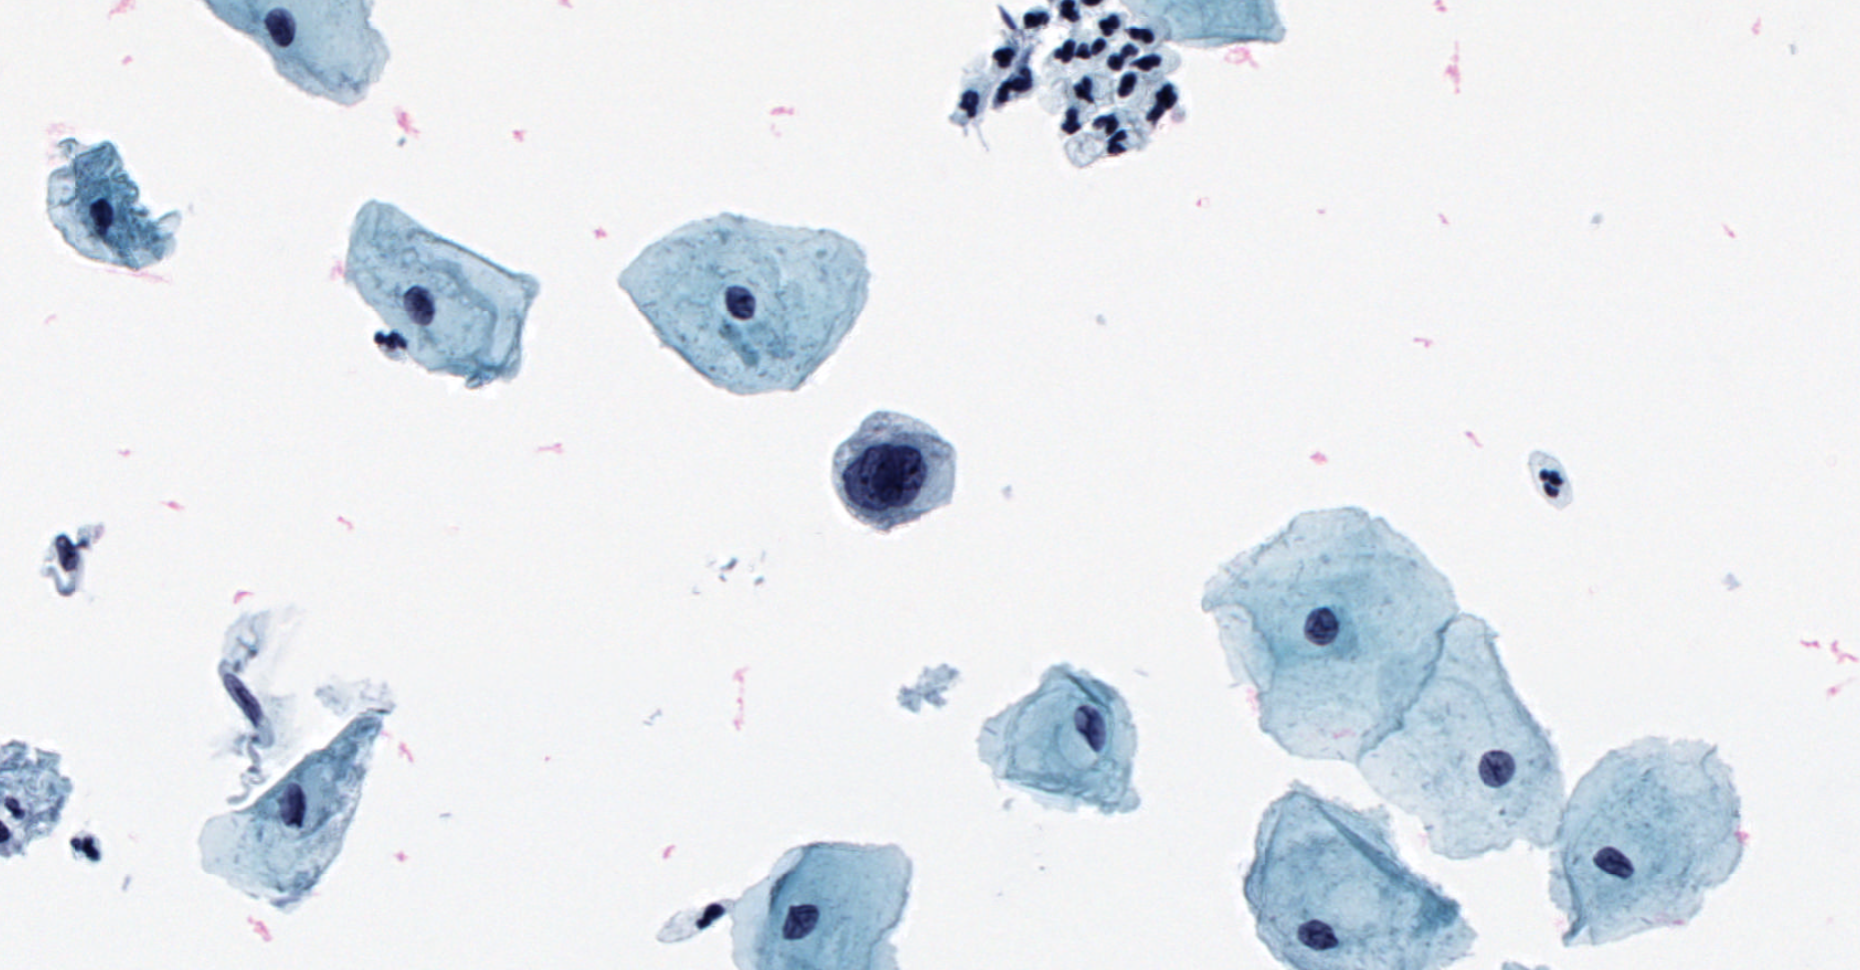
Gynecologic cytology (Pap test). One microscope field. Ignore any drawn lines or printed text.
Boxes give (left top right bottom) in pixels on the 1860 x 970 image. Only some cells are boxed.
1. Intermediate squamous cell(s): (170 681 470 912)
2. Intermediate squamous cell(s): (262 191 559 431)
3. Intermediate squamous cell(s): (618 180 916 434)
4. ASC-H: (776 375 983 622)
5. Intermediate squamous cell(s): (1169 480 1504 790)
6. Intermediate squamous cell(s): (1530 696 1810 970)